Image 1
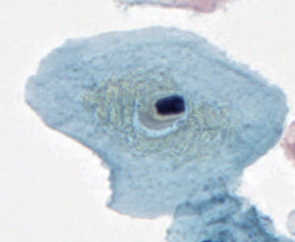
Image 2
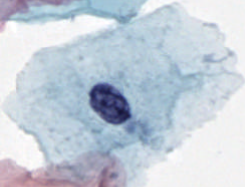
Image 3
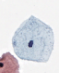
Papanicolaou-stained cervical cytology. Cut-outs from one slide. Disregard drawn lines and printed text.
Image 1: superficial squamous cell(s)
Image 2: intermediate squamous cell(s)
Image 3: intermediate squamous cell(s)